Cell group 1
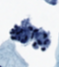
Cervical Pap test under the microscope.
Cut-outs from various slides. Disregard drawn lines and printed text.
Polymorphonuclear neutrophil(s).
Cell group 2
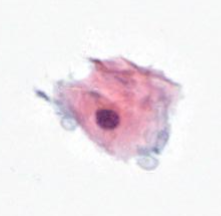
The finding here is superficial squamous cell(s).
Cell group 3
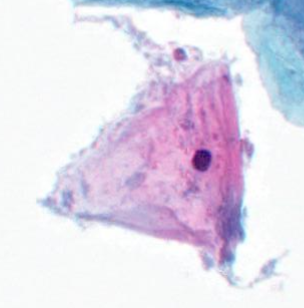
Seen here: superficial squamous cell(s) (category: normal cellular component).
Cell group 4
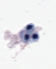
Lymphocyte(s).